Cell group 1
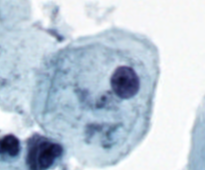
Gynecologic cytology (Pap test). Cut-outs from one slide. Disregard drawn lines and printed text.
Finding: intermediate squamous cell(s)
Category: normal cellular component
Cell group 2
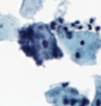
Finding: Gardnerella vaginalis
Category: organism
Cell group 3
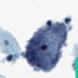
Finding: Gardnerella vaginalis
Category: organism